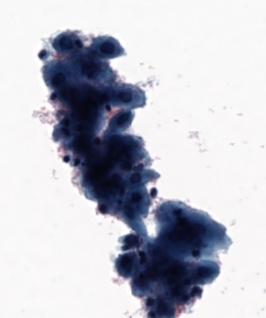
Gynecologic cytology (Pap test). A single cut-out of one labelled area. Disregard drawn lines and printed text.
Read as cell(s) infected with herpes simplex virus (HSV).